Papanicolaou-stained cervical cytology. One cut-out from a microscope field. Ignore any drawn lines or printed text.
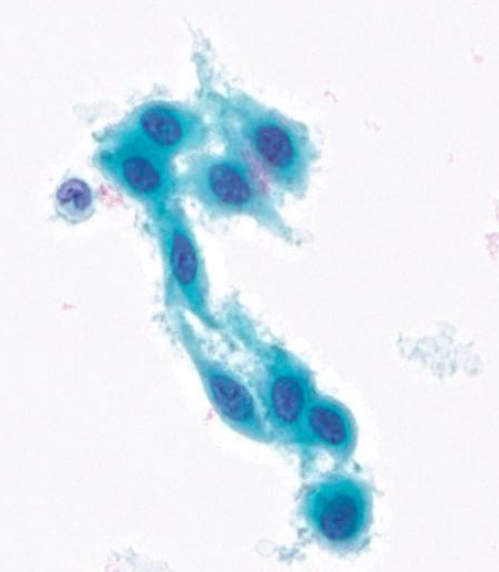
Finding: squamous metaplasia
Category: non-neoplastic finding